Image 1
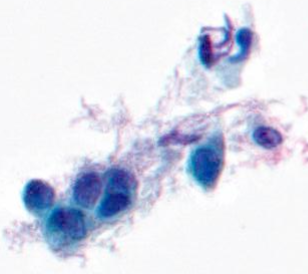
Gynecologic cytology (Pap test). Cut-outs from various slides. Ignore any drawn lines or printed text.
Interpretation: high-grade squamous intraepithelial lesion (HSIL).
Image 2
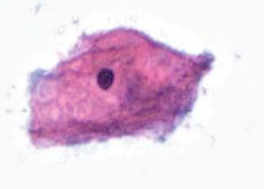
Seen here: shift in flora suggestive of bacterial vaginosis (category: organism).
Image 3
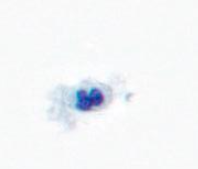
This shows polymorphonuclear neutrophil(s).
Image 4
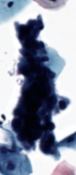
Endocervical cell(s).
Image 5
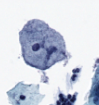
Shift in flora suggestive of bacterial vaginosis.